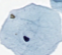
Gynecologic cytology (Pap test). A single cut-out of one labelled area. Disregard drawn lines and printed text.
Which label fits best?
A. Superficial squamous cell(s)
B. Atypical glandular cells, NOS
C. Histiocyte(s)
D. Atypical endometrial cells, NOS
A. Superficial squamous cell(s)